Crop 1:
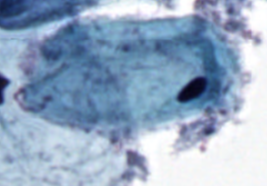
Pap test, light microscopy.
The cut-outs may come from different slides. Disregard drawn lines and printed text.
{"finding": "superficial squamous cell(s)", "category": "normal cellular component"}
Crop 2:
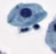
{"finding": "squamous metaplasia", "category": "non-neoplastic finding"}
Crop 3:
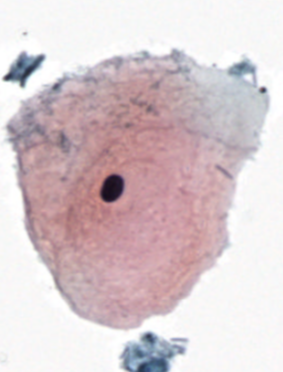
{"finding": "superficial squamous cell(s)", "category": "normal cellular component"}
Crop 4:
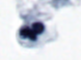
{"finding": "neutrophil(s)"}